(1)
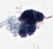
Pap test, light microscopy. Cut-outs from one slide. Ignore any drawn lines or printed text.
Atypical endocervical cells, not otherwise specified.
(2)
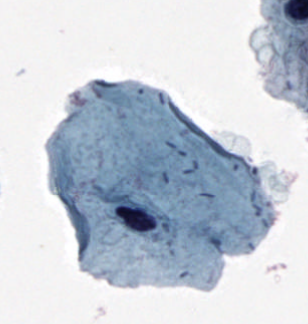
Seen here: intermediate squamous cell(s) (category: normal cellular component).